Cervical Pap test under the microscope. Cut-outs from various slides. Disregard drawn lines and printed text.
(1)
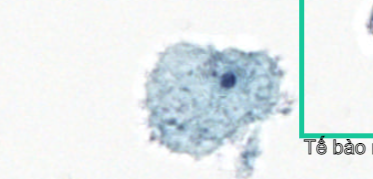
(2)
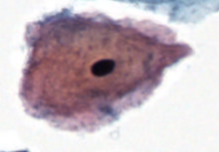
Image 1: superficial squamous cell(s)
Image 2: superficial squamous cell(s)